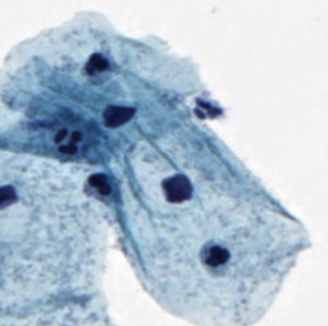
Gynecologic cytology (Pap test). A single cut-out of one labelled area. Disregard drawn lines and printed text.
Interpretation: intermediate squamous cell(s).